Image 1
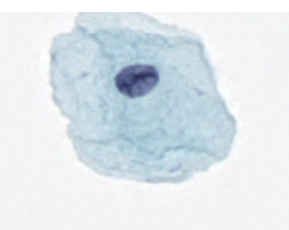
Cervical Pap test under the microscope.
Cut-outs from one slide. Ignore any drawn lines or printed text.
{"finding": "intermediate squamous cell(s)", "category": "normal cellular component"}
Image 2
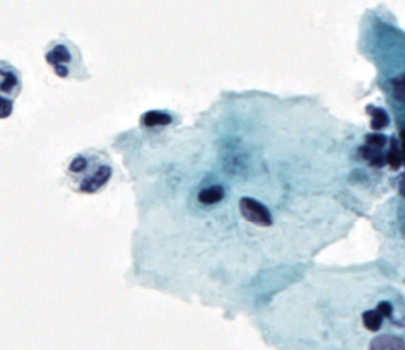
{"finding": "superficial squamous cell(s)", "category": "normal cellular component"}